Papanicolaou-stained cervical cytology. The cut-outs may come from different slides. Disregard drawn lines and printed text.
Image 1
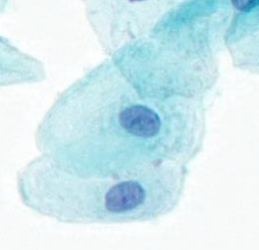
Interpretation: intermediate squamous cell(s).
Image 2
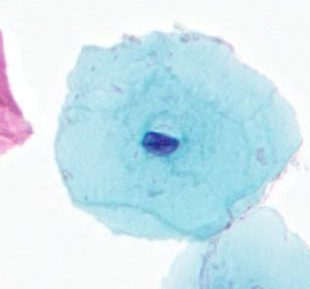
Intermediate squamous cell(s). Category: normal cellular component.
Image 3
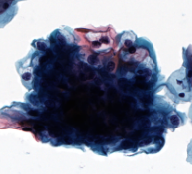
This shows LSIL.
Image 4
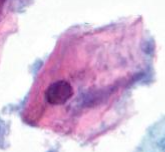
Seen here: keratotic change (category: non-neoplastic finding).
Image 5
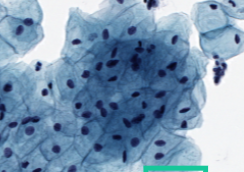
Seen here: intermediate squamous cell(s) (category: normal cellular component).
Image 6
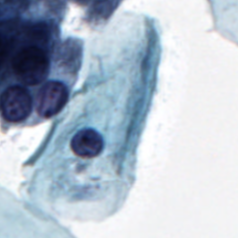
The finding here is intermediate squamous cell(s).